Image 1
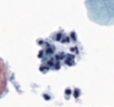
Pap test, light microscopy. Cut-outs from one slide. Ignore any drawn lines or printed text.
Read as polymorphonuclear neutrophil(s).
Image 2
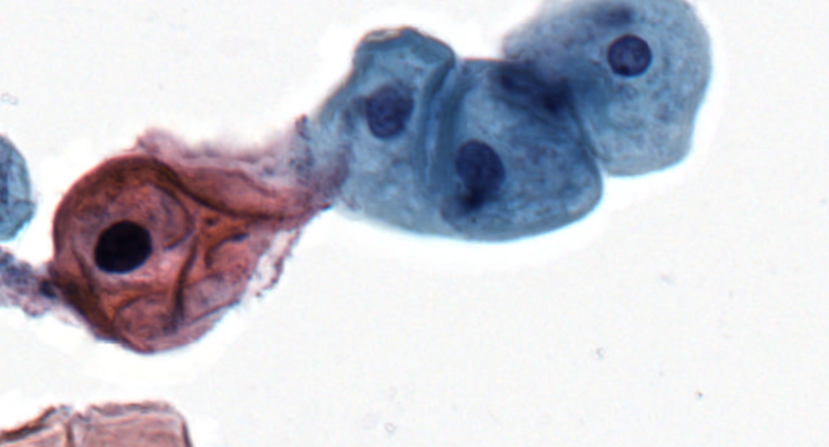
The finding here is ASC-US.
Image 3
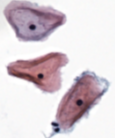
Superficial squamous cell(s).
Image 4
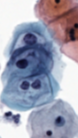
This shows low-grade squamous intraepithelial lesion (LSIL).
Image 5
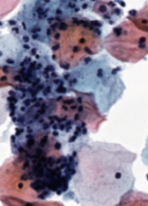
This shows polymorphonuclear neutrophil(s).
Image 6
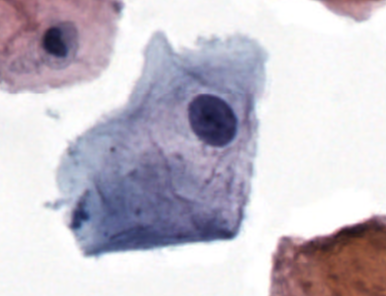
ASC-US. Category: epithelial cell abnormality, squamous.
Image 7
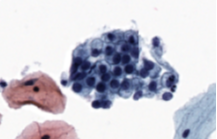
Endocervical cell(s). Category: normal cellular component.
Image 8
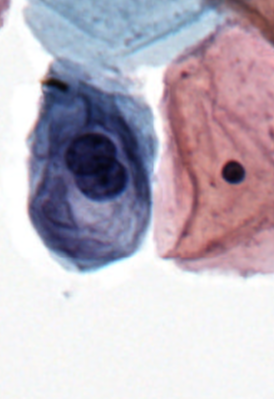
Read as low-grade squamous intraepithelial lesion (LSIL).